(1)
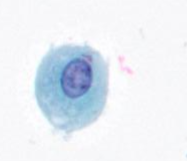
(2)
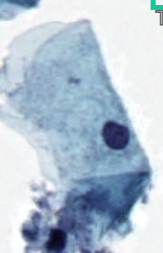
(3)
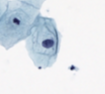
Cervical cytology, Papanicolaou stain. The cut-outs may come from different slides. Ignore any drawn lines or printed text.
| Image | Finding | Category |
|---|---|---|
| 1 | squamous metaplasia | non-neoplastic finding |
| 2 | superficial squamous cell(s) | normal cellular component |
| 3 | intermediate squamous cell(s) | normal cellular component |